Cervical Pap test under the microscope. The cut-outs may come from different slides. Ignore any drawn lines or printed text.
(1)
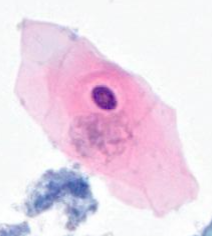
Finding: superficial squamous cell(s)
Category: normal cellular component
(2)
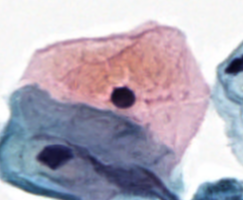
Finding: superficial squamous cell(s)
Category: normal cellular component
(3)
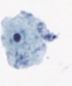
Finding: Gardnerella vaginalis (shift in flora suggestive of bacterial vaginosis)
Category: organism
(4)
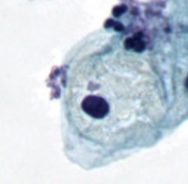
Finding: intermediate squamous cell(s)
Category: normal cellular component